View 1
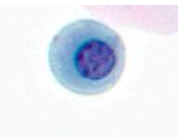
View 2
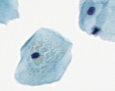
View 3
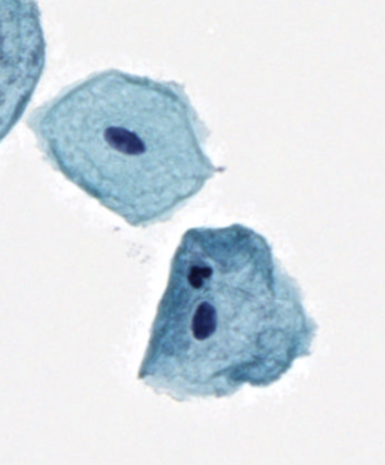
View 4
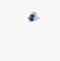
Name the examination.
Gynecologic cytology (Pap test).
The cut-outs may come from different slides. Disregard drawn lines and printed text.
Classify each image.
View 1: ASC-H
View 2: superficial squamous cell(s)
View 3: intermediate squamous cell(s)
View 4: neutrophil(s)